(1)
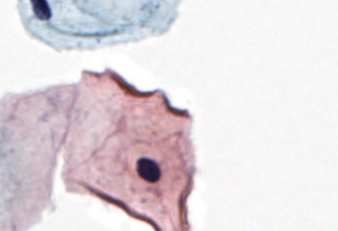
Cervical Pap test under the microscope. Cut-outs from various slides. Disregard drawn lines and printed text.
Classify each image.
The finding here is superficial squamous cell(s).
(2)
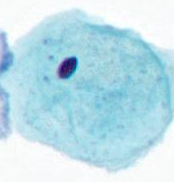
Read as intermediate squamous cell(s).
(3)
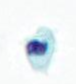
This shows neutrophil(s).
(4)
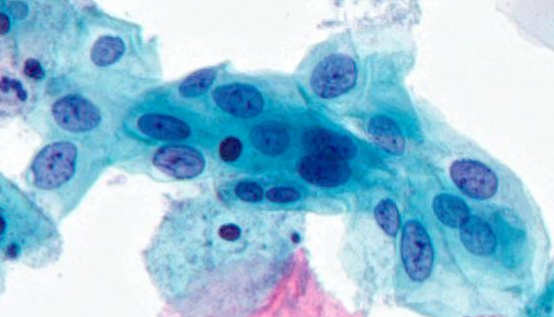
Squamous metaplasia. Category: non-neoplastic finding.
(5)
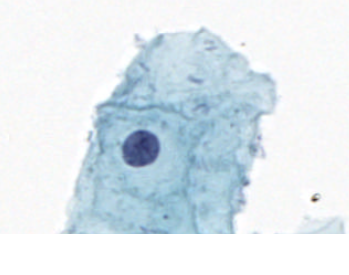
This shows intermediate squamous cell(s).
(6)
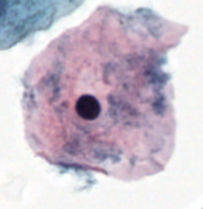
Seen here: superficial squamous cell(s) (category: normal cellular component).
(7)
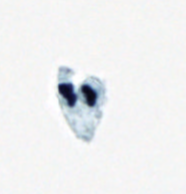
The finding here is neutrophil(s).
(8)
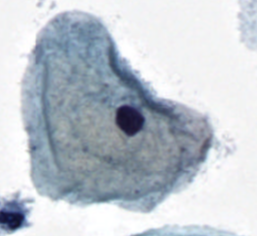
Superficial squamous cell(s). Category: normal cellular component.